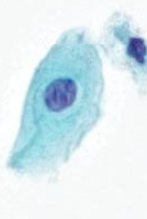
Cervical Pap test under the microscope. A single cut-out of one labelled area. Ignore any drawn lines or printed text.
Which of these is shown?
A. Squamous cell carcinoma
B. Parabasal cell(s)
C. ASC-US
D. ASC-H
C. ASC-US